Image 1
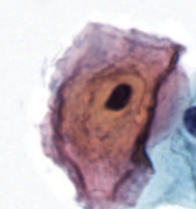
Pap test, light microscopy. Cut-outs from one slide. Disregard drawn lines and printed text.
Superficial squamous cell(s). Category: normal cellular component.
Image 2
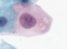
This shows ASC-US.
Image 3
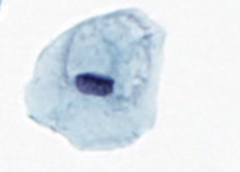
The finding here is intermediate squamous cell(s).